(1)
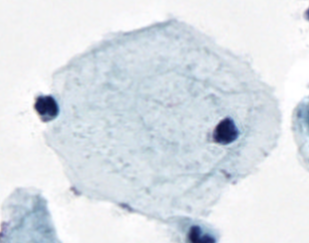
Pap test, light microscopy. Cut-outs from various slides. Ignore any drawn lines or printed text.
The finding here is superficial squamous cell(s).
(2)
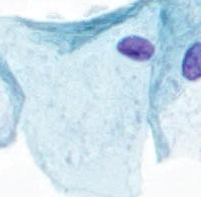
The finding here is intermediate squamous cell(s).
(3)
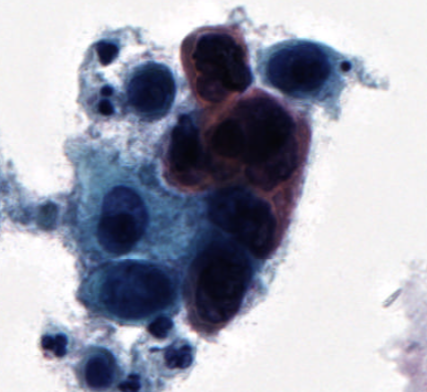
The finding here is high-grade squamous intraepithelial lesion (HSIL).
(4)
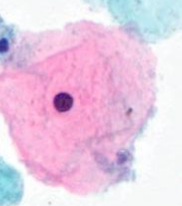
Interpretation: superficial squamous cell(s).
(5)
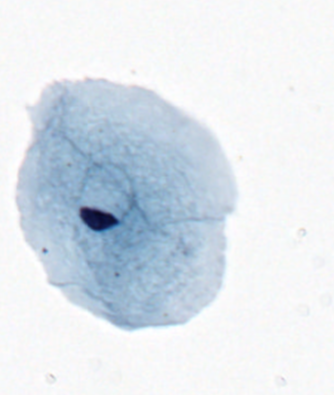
Superficial squamous cell(s).